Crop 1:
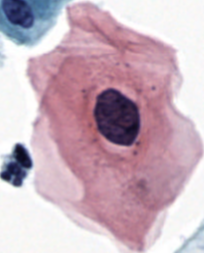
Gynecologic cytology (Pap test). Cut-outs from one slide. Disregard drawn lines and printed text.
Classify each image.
Seen here: low-grade squamous intraepithelial lesion (LSIL) (category: epithelial cell abnormality, squamous).
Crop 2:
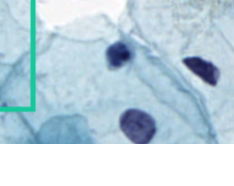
Intermediate squamous cell(s).
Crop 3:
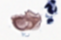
The finding here is keratotic change.
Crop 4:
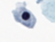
This shows atypical squamous cells of undetermined significance (ASC-US).